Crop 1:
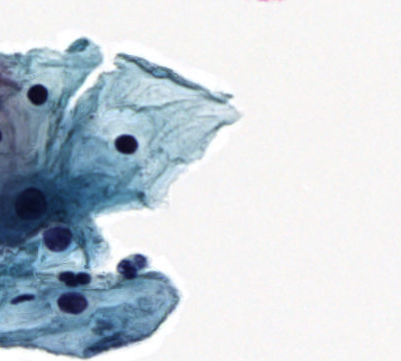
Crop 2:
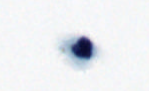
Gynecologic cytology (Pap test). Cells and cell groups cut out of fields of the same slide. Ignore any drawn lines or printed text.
Crop 1: intermediate squamous cell(s)
Crop 2: polymorphonuclear neutrophil(s)